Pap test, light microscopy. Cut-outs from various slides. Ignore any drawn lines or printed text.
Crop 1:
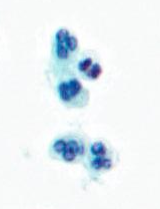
Read as neutrophil(s).
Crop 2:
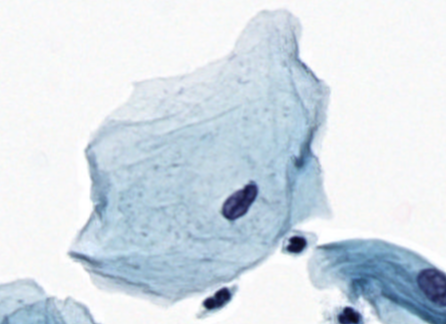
Read as intermediate squamous cell(s).
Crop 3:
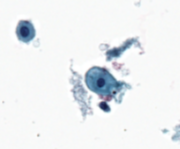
Seen here: intermediate squamous cell(s) (category: normal cellular component).
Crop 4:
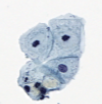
Seen here: intermediate squamous cell(s) (category: normal cellular component).
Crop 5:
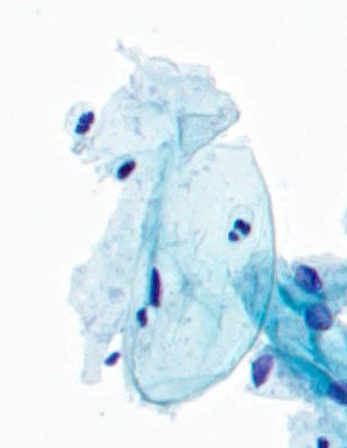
Read as intermediate squamous cell(s).